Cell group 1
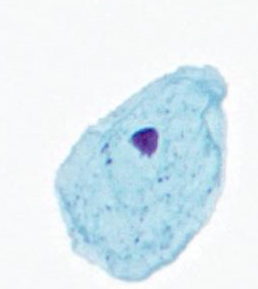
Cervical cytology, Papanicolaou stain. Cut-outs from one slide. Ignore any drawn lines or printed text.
This shows intermediate squamous cell(s).
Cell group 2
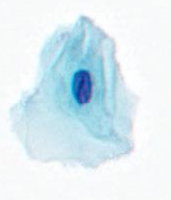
Intermediate squamous cell(s). Category: normal cellular component.
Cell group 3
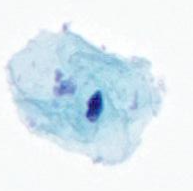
The finding here is superficial squamous cell(s).
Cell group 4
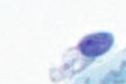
The finding here is endocervical cell(s).
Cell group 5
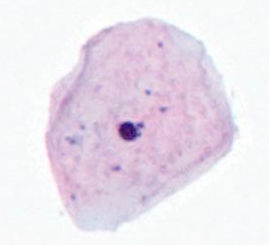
The finding here is superficial squamous cell(s).
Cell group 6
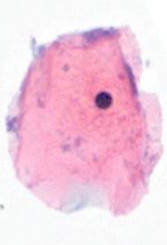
Interpretation: superficial squamous cell(s).
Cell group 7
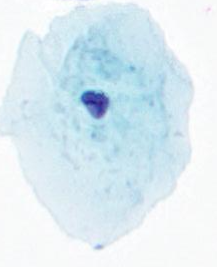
Interpretation: intermediate squamous cell(s).
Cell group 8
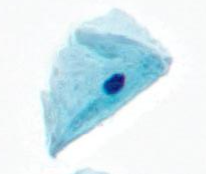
This shows superficial squamous cell(s).